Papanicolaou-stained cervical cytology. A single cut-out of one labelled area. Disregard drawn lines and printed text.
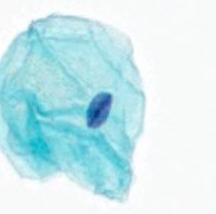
Interpretation: intermediate squamous cell(s).